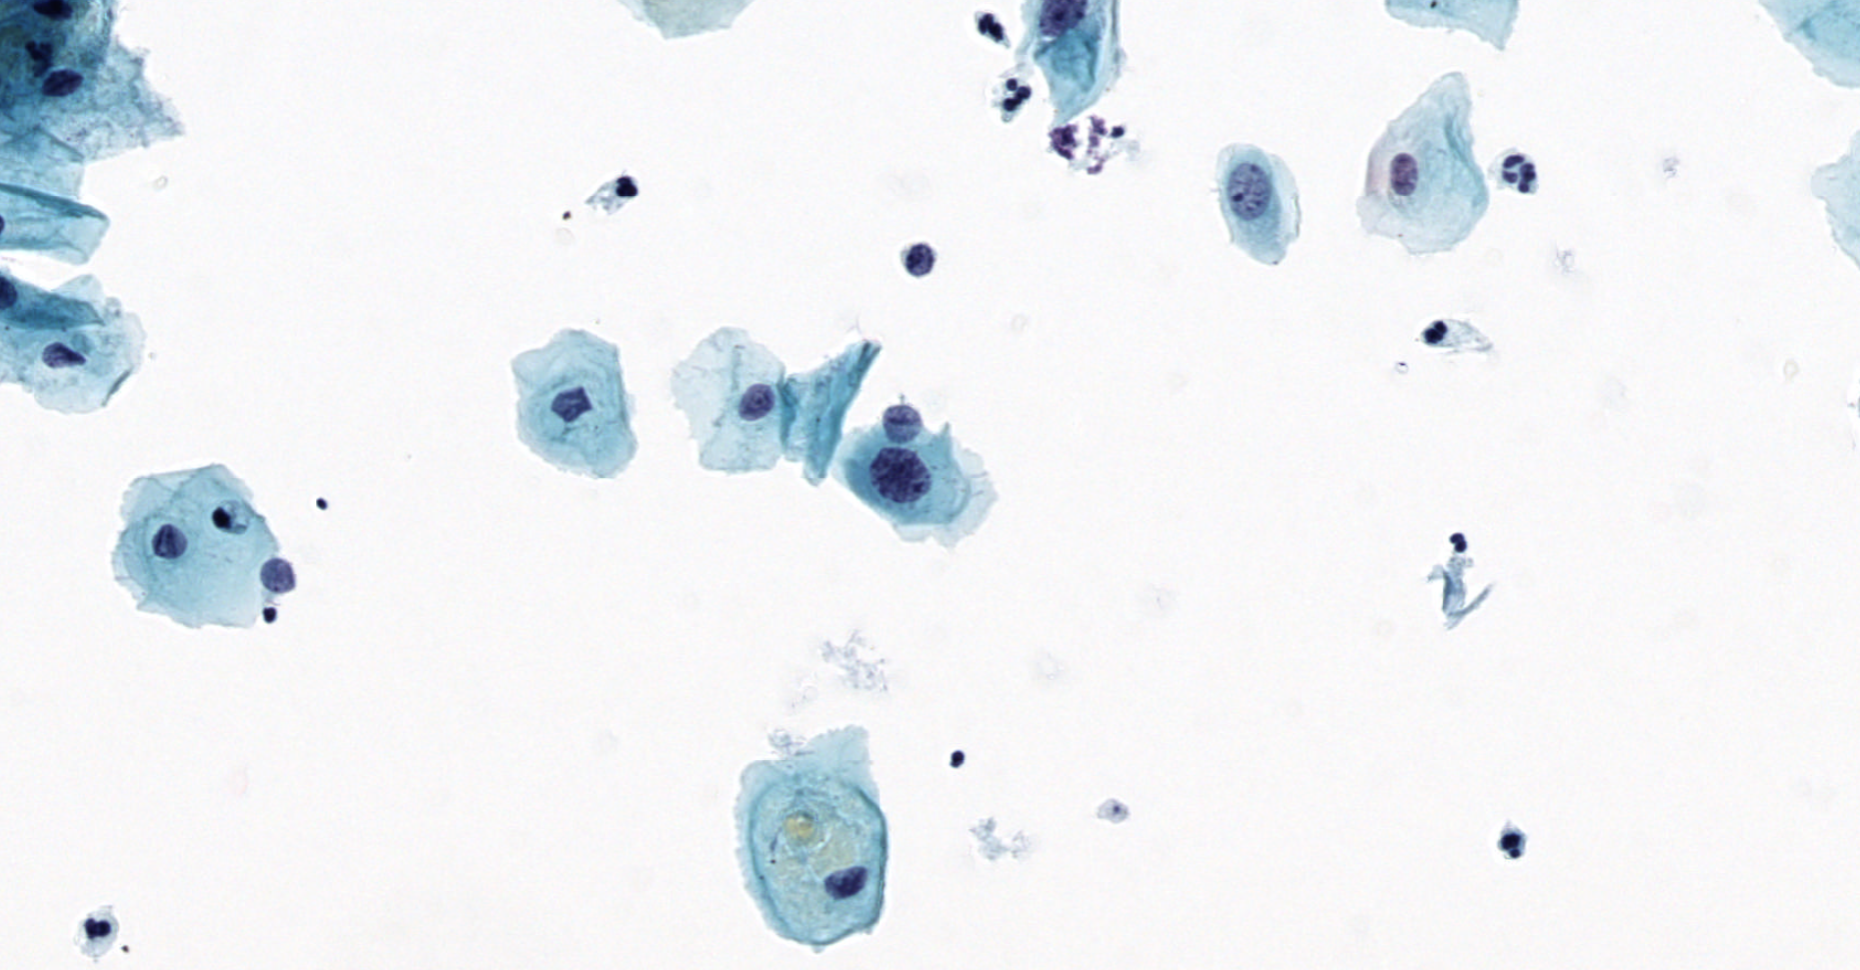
Pap test, light microscopy.
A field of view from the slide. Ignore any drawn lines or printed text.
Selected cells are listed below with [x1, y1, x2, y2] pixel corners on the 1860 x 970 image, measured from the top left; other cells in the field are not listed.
1. Intermediate squamous cell(s): [39, 434, 347, 665]
2. Intermediate squamous cell(s): [555, 724, 1003, 970]
3. Atypical squamous cells of undetermined significance (ASC-US): [821, 379, 1029, 546]
4. Atypical squamous cells of undetermined significance (ASC-US): [1154, 117, 1351, 316]
5. Intermediate squamous cell(s): [1340, 49, 1663, 289]